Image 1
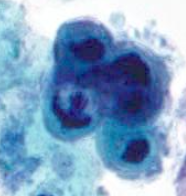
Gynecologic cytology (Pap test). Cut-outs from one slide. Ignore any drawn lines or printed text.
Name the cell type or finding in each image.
Low-grade squamous intraepithelial lesion (LSIL). Category: epithelial cell abnormality, squamous.
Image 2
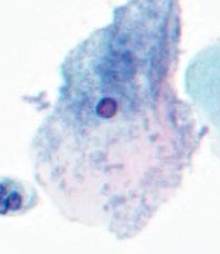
Gardnerella vaginalis.
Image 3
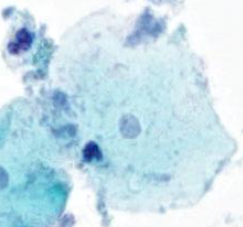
Gardnerella vaginalis. Category: organism.
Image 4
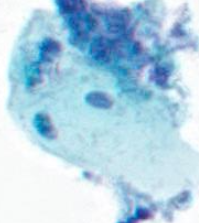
Seen here: superficial squamous cell(s) (category: normal cellular component).
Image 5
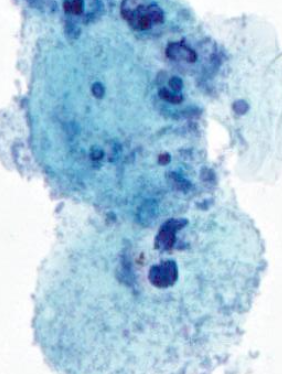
The finding here is Gardnerella vaginalis.
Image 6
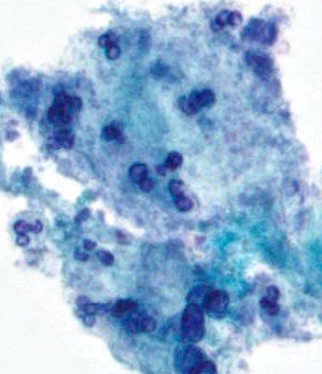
Atypical squamous cells of undetermined significance (ASC-US). Category: epithelial cell abnormality, squamous.
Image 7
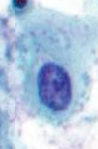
Atypical squamous cells of undetermined significance (ASC-US).
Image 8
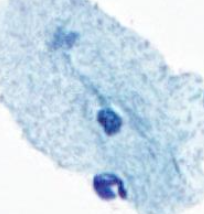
This shows Gardnerella vaginalis.